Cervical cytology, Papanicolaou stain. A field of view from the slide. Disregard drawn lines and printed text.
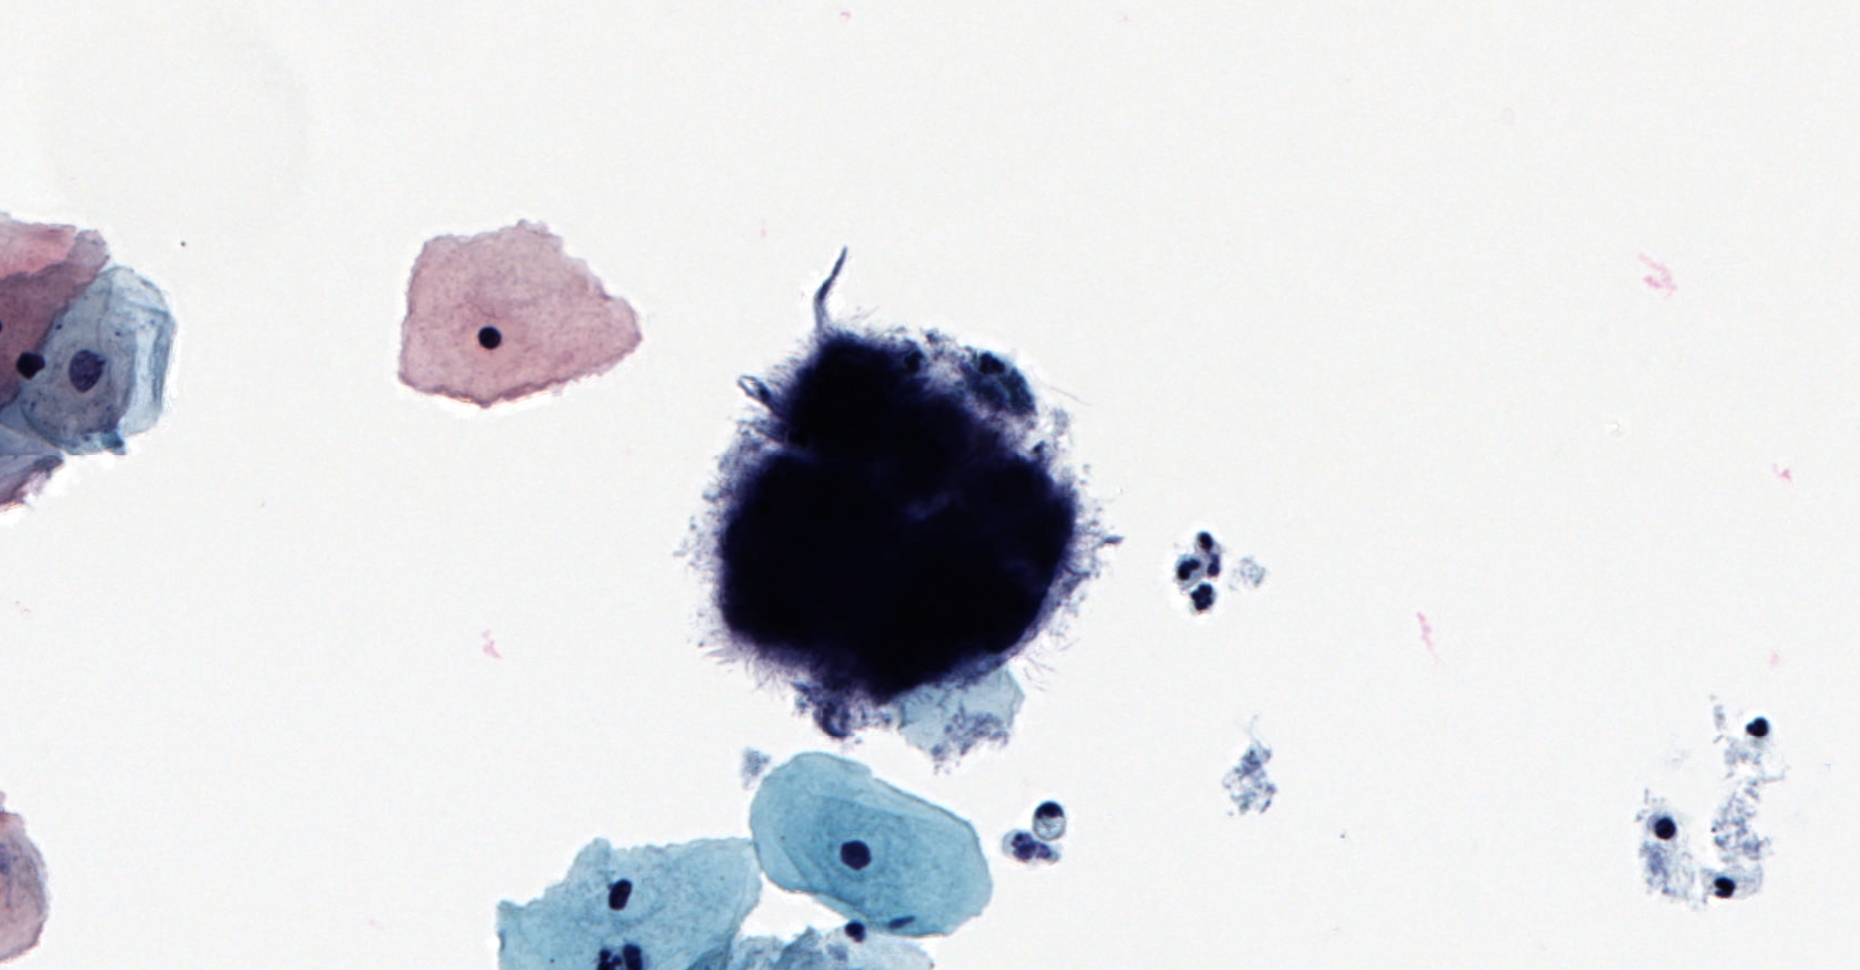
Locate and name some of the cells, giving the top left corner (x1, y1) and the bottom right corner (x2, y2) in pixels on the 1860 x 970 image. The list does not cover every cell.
1. Intermediate squamous cell(s): x1=0, y1=206, x2=245, y2=480
2. Superficial squamous cell(s): x1=299, y1=178, x2=656, y2=425
3. Bacteria morphologically consistent with Actinomyces spp.: x1=631, y1=237, x2=1206, y2=731
4. Intermediate squamous cell(s): x1=725, y1=727, x2=1053, y2=965